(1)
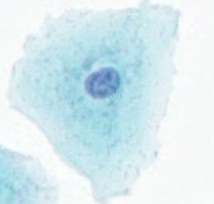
Pap test, light microscopy.
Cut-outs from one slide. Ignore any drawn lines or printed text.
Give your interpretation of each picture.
This shows intermediate squamous cell(s).
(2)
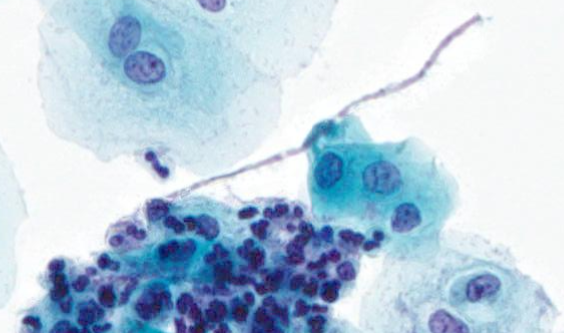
Fungal organisms morphologically consistent with Candida spp. Category: organism.
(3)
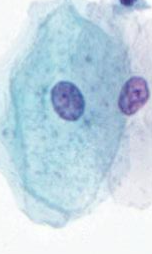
Intermediate squamous cell(s).